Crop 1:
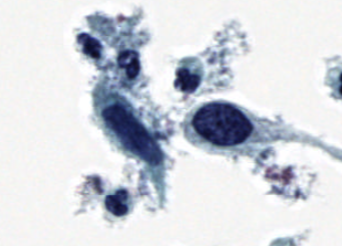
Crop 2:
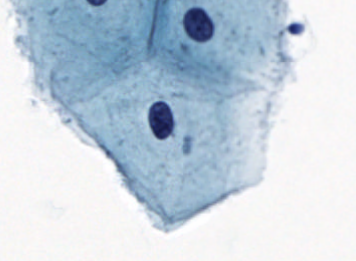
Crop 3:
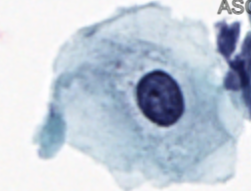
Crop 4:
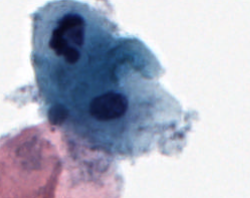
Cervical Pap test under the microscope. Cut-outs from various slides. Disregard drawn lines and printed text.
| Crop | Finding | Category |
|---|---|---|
| 1 | squamous cell carcinoma | epithelial cell abnormality, squamous |
| 2 | intermediate squamous cell(s) | normal cellular component |
| 3 | LSIL | epithelial cell abnormality, squamous |
| 4 | intermediate squamous cell(s) | normal cellular component |